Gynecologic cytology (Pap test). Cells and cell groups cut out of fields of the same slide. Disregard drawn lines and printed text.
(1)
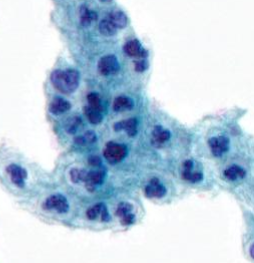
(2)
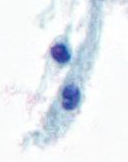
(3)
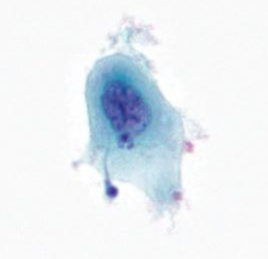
{"image_1": "neutrophil(s)", "image_2": "neutrophil(s)", "image_3": "ASC-H"}